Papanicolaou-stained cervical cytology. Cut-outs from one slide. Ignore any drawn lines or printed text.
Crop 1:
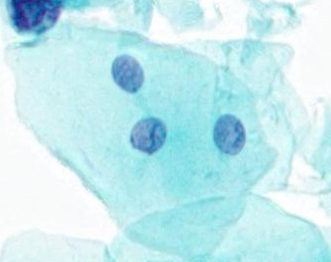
Interpretation: intermediate squamous cell(s).
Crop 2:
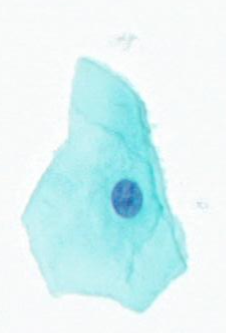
This shows intermediate squamous cell(s).
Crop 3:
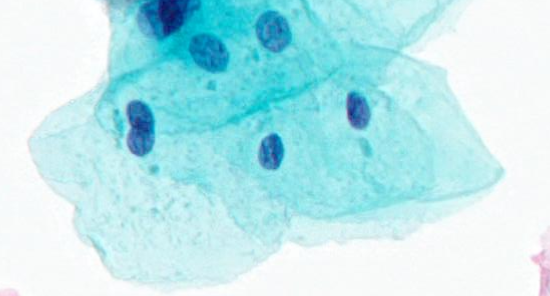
Read as intermediate squamous cell(s).
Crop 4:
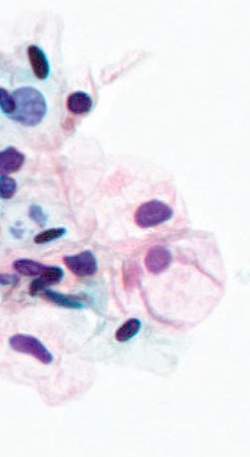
Seen here: atypical squamous cells of undetermined significance (ASC-US) (category: epithelial cell abnormality, squamous).
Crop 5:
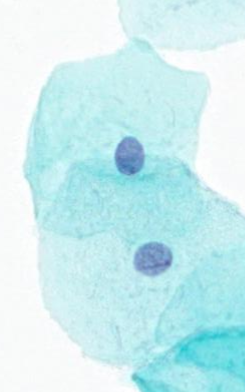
This shows intermediate squamous cell(s).
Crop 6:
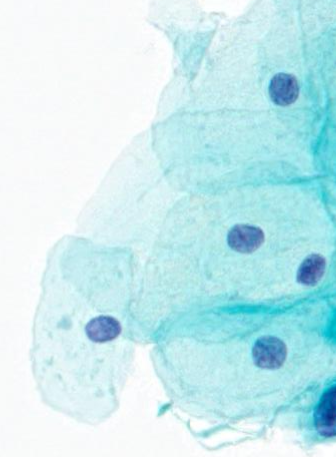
This shows intermediate squamous cell(s).
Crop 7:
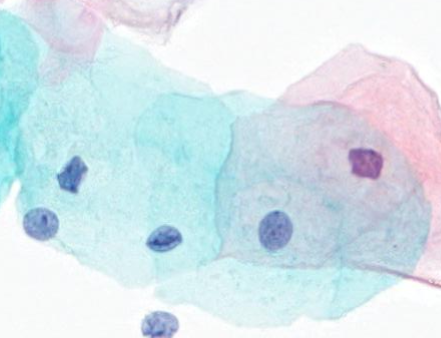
This shows intermediate squamous cell(s).
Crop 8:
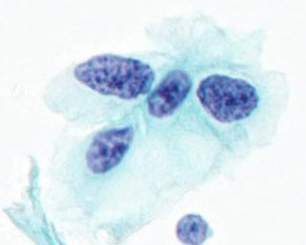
ASC-H.